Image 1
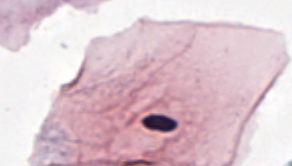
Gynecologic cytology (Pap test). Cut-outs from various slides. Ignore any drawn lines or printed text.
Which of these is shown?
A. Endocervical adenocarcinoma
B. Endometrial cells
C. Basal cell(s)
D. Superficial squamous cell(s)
D. Superficial squamous cell(s)
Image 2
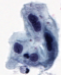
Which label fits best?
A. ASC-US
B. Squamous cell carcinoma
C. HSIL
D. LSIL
D. LSIL